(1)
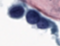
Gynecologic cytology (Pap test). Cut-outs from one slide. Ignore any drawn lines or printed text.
Read as high-grade squamous intraepithelial lesion (HSIL).
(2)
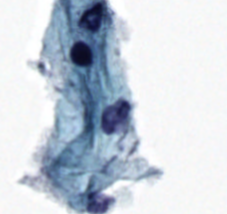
Read as intermediate squamous cell(s).
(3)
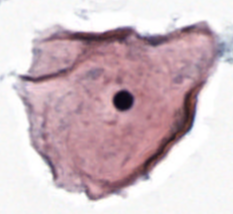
Read as superficial squamous cell(s).
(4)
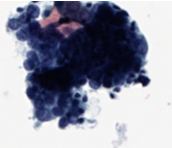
The finding here is endometrial cells.
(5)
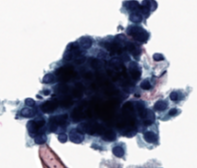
Interpretation: endometrial cells.
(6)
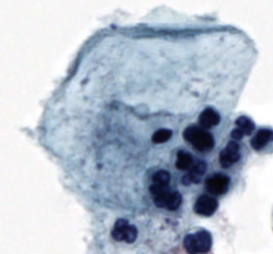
Read as intermediate squamous cell(s).
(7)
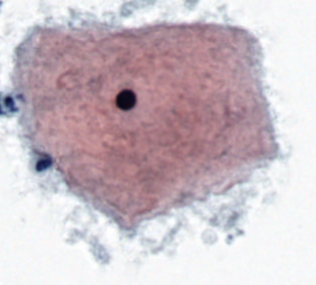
Superficial squamous cell(s).
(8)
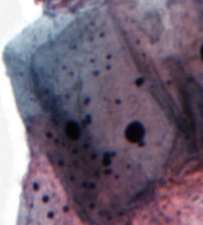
This shows superficial squamous cell(s).